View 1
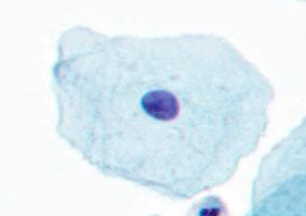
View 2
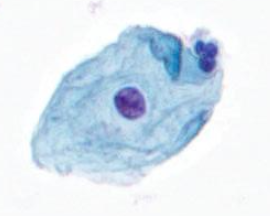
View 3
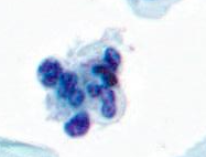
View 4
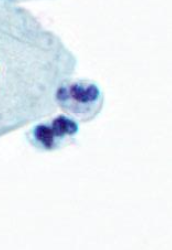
Gynecologic cytology (Pap test).
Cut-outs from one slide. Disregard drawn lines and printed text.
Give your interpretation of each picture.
View 1: intermediate squamous cell(s)
View 2: intermediate squamous cell(s)
View 3: neutrophil(s)
View 4: neutrophil(s)